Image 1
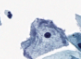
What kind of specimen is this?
Papanicolaou-stained cervical cytology.
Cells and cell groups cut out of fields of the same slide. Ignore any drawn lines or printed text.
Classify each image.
The finding here is Gardnerella vaginalis (shift in flora suggestive of bacterial vaginosis).
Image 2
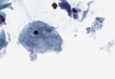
The finding here is Gardnerella vaginalis (shift in flora suggestive of bacterial vaginosis).